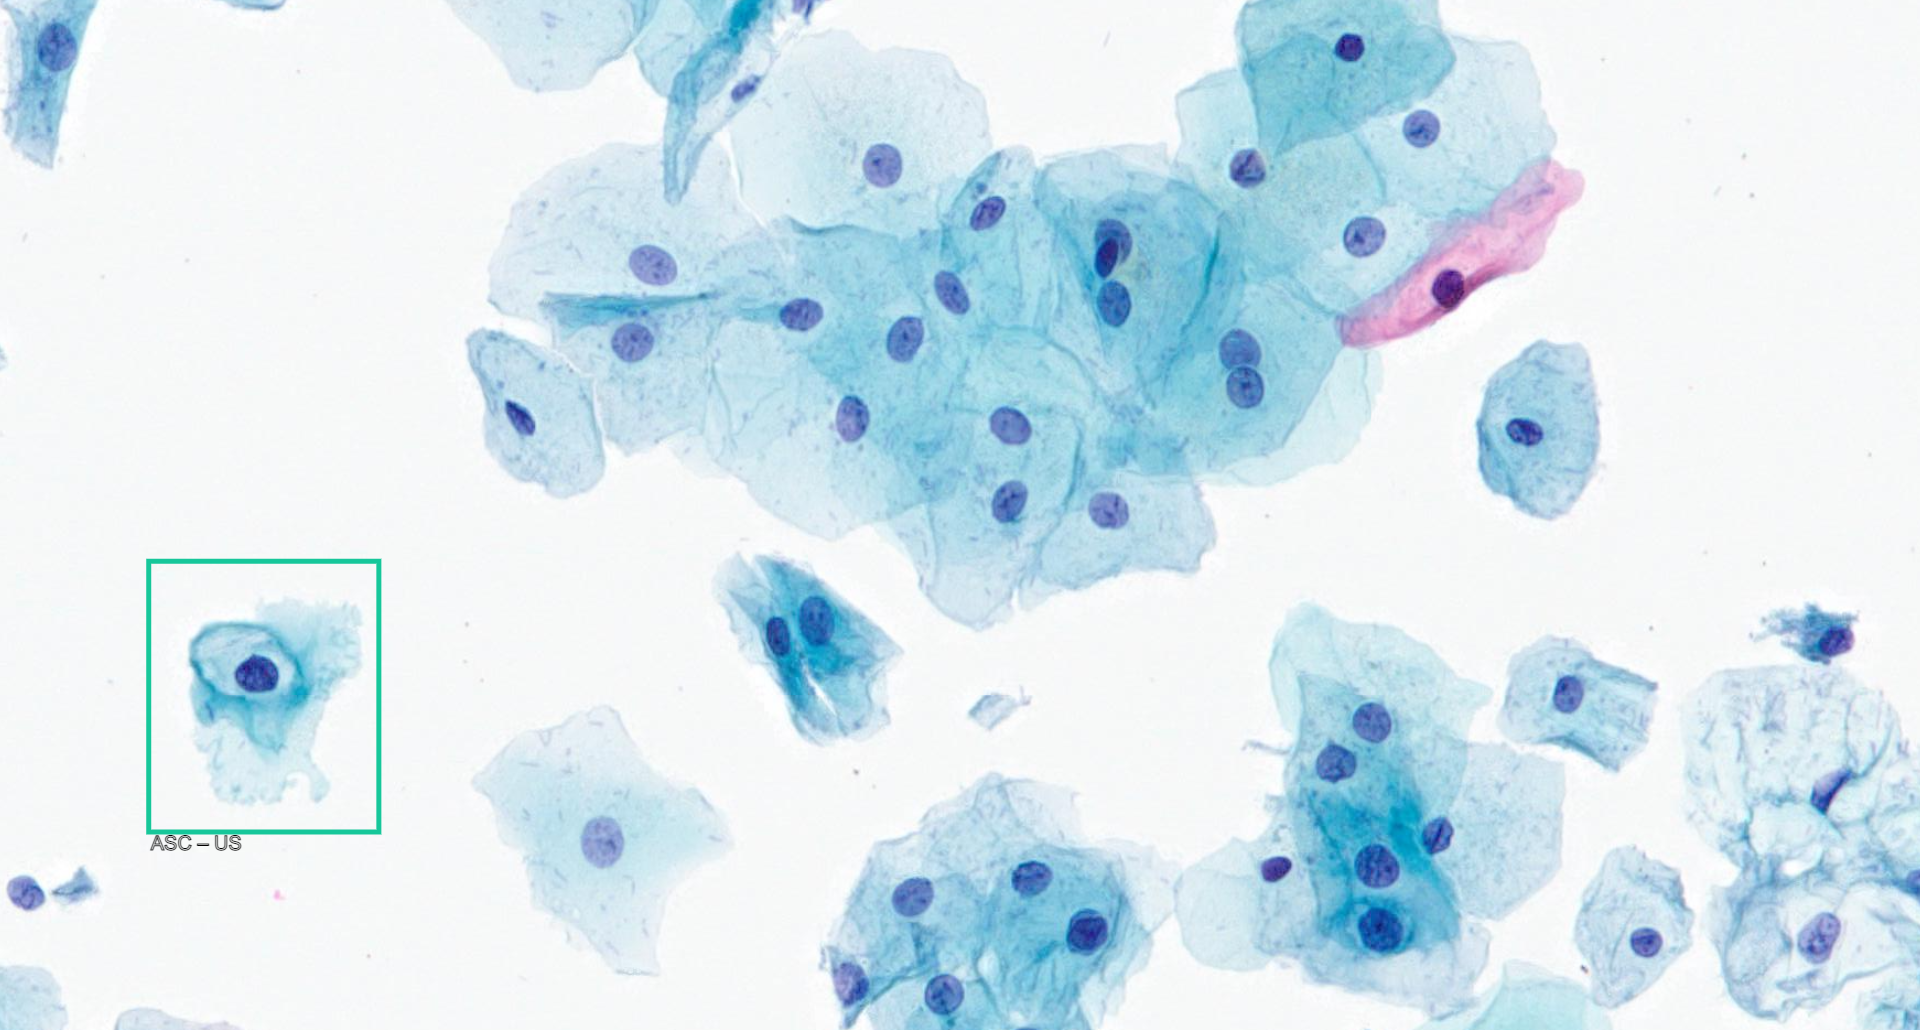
Cervical Pap test under the microscope.
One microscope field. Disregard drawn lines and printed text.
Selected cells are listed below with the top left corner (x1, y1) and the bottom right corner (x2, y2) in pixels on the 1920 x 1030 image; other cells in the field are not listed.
- x1=149, y1=561, x2=379, y2=832: ASC-US
- x1=449, y1=683, x2=796, y2=1006: intermediate squamous cell(s)
- x1=1451, y1=322, x2=1627, y2=568: superficial squamous cell(s)